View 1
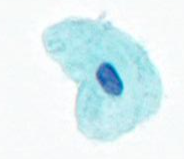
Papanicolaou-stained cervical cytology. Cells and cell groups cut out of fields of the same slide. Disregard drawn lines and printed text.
Finding: intermediate squamous cell(s)
Category: normal cellular component
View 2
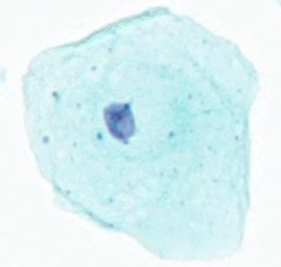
Finding: intermediate squamous cell(s)
Category: normal cellular component
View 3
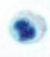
Finding: polymorphonuclear neutrophil(s)
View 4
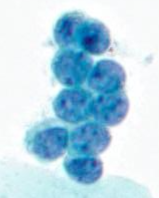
Finding: ASC-H
Category: epithelial cell abnormality, squamous
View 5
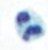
Finding: polymorphonuclear neutrophil(s)